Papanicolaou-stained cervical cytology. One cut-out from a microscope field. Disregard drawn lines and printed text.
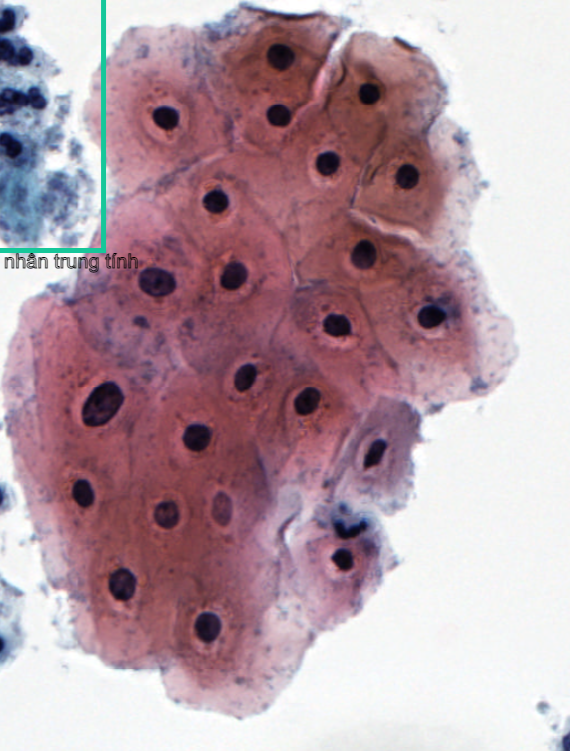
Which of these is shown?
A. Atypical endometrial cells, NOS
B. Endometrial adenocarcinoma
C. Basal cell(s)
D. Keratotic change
D. Keratotic change